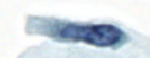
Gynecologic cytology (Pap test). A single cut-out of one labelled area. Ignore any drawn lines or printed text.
Finding: endocervical glandular cell(s)
Category: normal cellular component